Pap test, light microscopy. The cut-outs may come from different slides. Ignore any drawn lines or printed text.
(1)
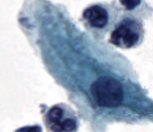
The finding here is intermediate squamous cell(s).
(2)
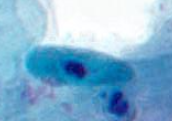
Read as squamous metaplasia.
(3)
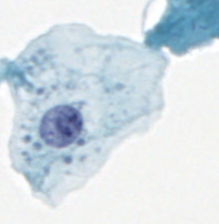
Seen here: intermediate squamous cell(s) (category: normal cellular component).
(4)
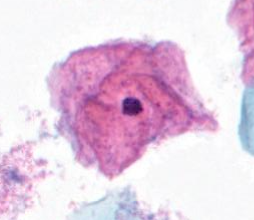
Seen here: superficial squamous cell(s) (category: normal cellular component).
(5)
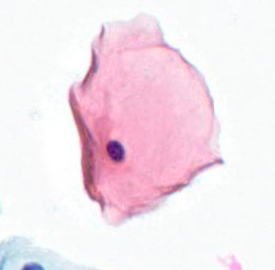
Seen here: superficial squamous cell(s) (category: normal cellular component).
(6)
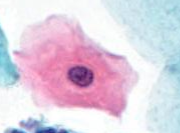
Read as keratotic change.